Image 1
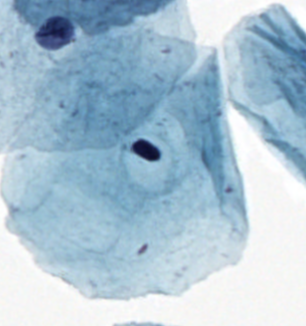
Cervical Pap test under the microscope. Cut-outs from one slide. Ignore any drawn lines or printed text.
{"finding": "superficial squamous cell(s)", "category": "normal cellular component"}
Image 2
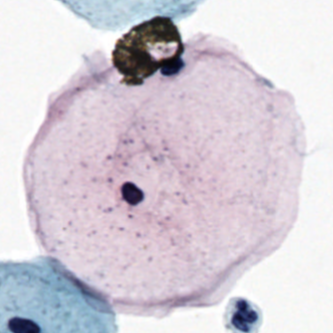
{"finding": "superficial squamous cell(s)", "category": "normal cellular component"}
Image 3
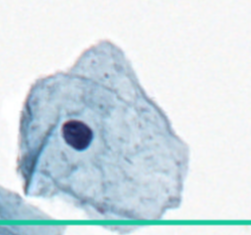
{"finding": "intermediate squamous cell(s)", "category": "normal cellular component"}